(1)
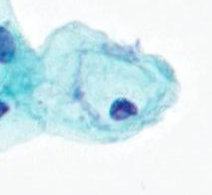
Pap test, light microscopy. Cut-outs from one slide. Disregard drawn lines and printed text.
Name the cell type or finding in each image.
ASC-US.
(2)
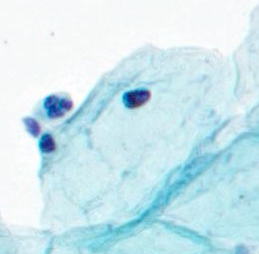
Read as superficial squamous cell(s).
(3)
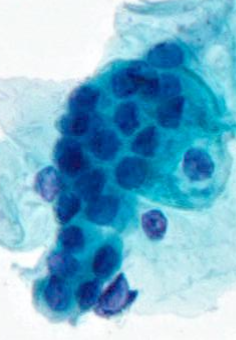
This shows endocervical glandular cell(s).
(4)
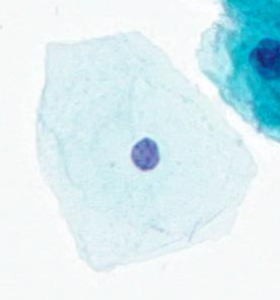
Intermediate squamous cell(s). Category: normal cellular component.
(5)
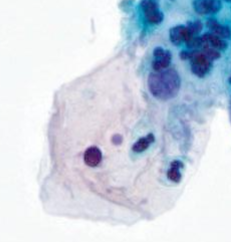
Superficial squamous cell(s). Category: normal cellular component.